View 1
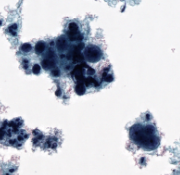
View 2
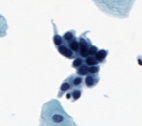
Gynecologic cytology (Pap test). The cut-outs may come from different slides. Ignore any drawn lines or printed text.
View 1: adenocarcinoma, NOS
View 2: squamous metaplasia